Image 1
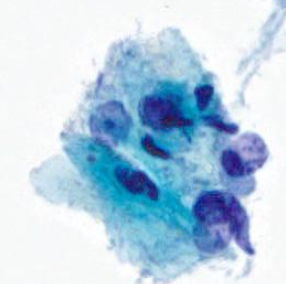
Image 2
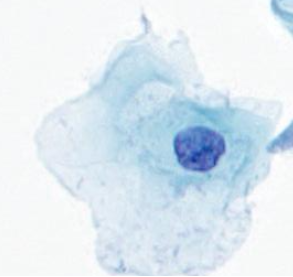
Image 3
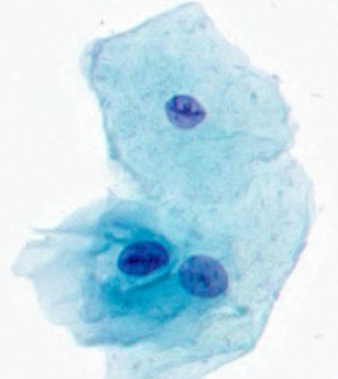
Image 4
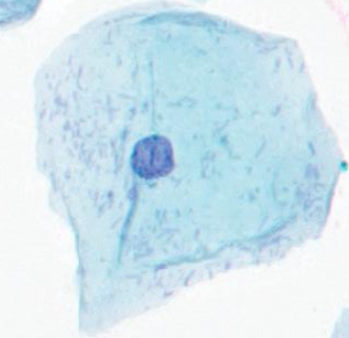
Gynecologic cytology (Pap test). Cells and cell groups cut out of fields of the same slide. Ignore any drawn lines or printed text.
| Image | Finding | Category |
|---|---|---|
| 1 | intermediate squamous cell(s) | normal cellular component |
| 2 | intermediate squamous cell(s) | normal cellular component |
| 3 | intermediate squamous cell(s) | normal cellular component |
| 4 | intermediate squamous cell(s) | normal cellular component |